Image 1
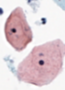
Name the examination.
Papanicolaou-stained cervical cytology.
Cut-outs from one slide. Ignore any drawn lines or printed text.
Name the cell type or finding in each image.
The finding here is superficial squamous cell(s).
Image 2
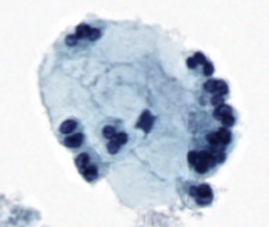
The finding here is neutrophil(s).
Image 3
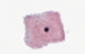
Superficial squamous cell(s).
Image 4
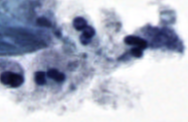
The finding here is neutrophil(s).
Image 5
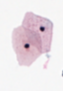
The finding here is superficial squamous cell(s).